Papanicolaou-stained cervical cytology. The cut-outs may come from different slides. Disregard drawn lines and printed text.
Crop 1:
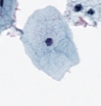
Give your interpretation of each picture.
Intermediate squamous cell(s).
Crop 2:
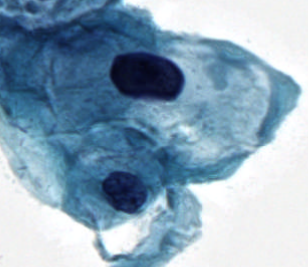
LSIL.
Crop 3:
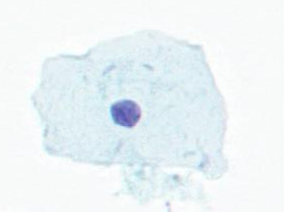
Seen here: intermediate squamous cell(s) (category: normal cellular component).
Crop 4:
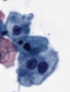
ASC-US.
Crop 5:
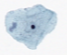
Read as superficial squamous cell(s).